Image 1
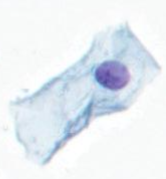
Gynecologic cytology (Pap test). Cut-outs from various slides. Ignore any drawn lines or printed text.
Intermediate squamous cell(s). Category: normal cellular component.
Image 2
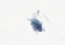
Trichomonas vaginalis.
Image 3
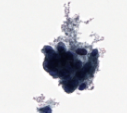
Interpretation: high-grade squamous intraepithelial lesion (HSIL).
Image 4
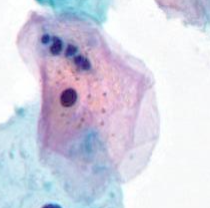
This shows superficial squamous cell(s).
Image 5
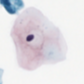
This shows superficial squamous cell(s).